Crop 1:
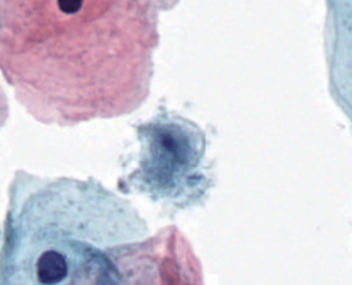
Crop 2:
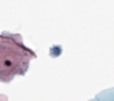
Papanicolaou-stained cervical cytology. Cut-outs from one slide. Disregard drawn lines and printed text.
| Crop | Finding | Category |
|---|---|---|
| 1 | Trichomonas vaginalis | organism |
| 2 | Trichomonas vaginalis | organism |